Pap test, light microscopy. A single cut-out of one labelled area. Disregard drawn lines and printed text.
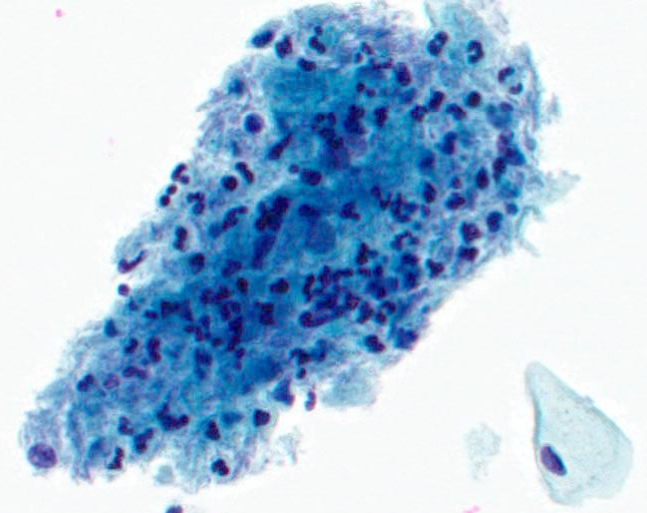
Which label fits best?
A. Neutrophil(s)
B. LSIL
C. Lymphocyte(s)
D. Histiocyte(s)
A. Neutrophil(s)